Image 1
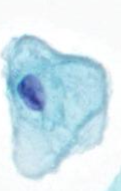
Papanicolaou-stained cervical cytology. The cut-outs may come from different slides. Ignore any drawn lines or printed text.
Intermediate squamous cell(s). Category: normal cellular component.
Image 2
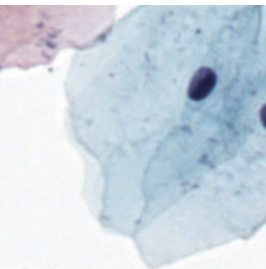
Read as superficial squamous cell(s).
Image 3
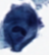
The finding here is Gardnerella vaginalis (shift in flora suggestive of bacterial vaginosis).
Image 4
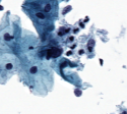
Read as polymorphonuclear neutrophil(s).
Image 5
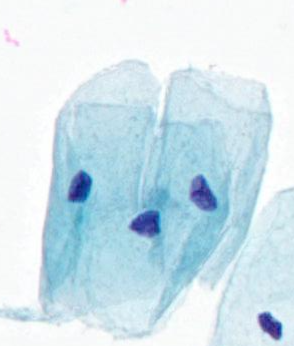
The finding here is intermediate squamous cell(s).